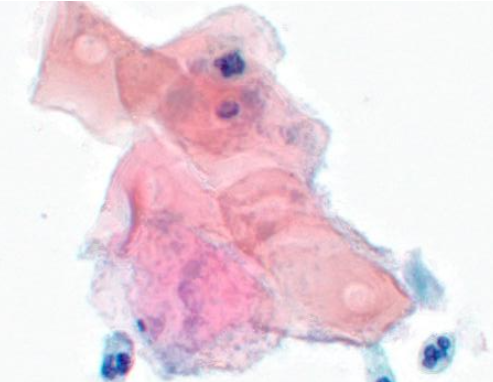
Cervical cytology, Papanicolaou stain.
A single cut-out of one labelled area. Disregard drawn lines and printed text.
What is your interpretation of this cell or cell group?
Superficial squamous cell(s). Category: normal cellular component.